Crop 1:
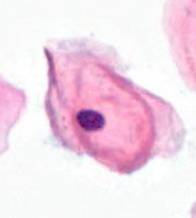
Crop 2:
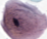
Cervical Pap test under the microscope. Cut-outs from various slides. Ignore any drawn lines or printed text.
Crop 1: superficial squamous cell(s)
Crop 2: superficial squamous cell(s)